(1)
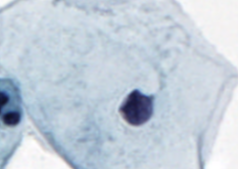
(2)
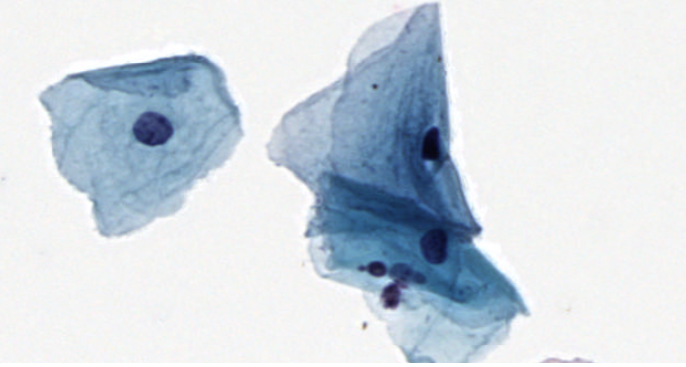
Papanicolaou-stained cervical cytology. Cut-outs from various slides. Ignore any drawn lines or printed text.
{"image_1": "intermediate squamous cell(s)", "image_2": "intermediate squamous cell(s)"}